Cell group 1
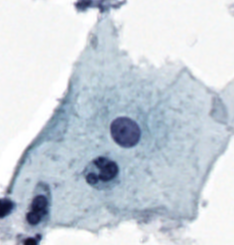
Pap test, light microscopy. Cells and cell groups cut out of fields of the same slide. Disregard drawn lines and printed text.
Finding: intermediate squamous cell(s)
Category: normal cellular component
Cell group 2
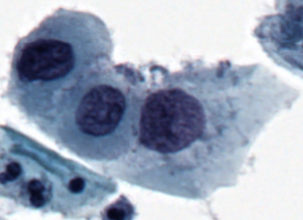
Finding: atypical squamous cells, cannot exclude HSIL (ASC-H)
Category: epithelial cell abnormality, squamous